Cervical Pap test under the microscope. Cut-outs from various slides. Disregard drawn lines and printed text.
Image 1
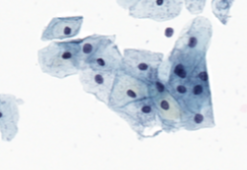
Finding: intermediate squamous cell(s)
Category: normal cellular component
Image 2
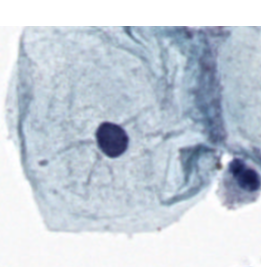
Finding: intermediate squamous cell(s)
Category: normal cellular component
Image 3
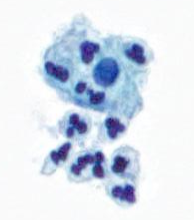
Finding: neutrophil(s)
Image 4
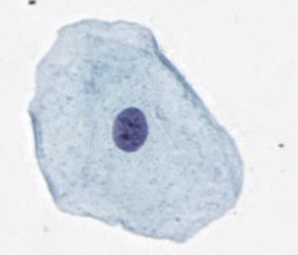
Finding: intermediate squamous cell(s)
Category: normal cellular component
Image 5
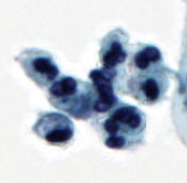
Finding: neutrophil(s)
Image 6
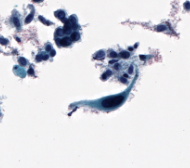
Finding: squamous cell carcinoma (SCC)
Category: epithelial cell abnormality, squamous